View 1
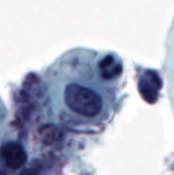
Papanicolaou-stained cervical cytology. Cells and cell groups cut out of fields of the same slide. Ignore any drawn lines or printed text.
Seen here: atypical squamous cells, cannot exclude HSIL (ASC-H) (category: epithelial cell abnormality, squamous).
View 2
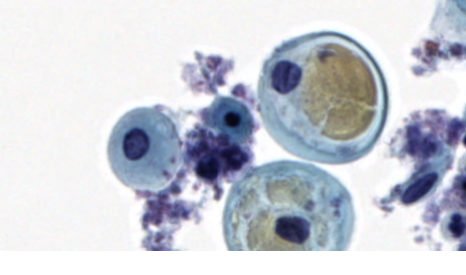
Parabasal cell(s).
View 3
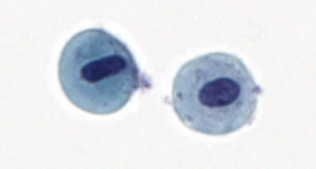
Read as atypical squamous cells, cannot exclude HSIL (ASC-H).
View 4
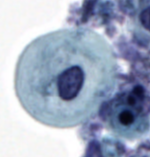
Interpretation: parabasal cell(s).
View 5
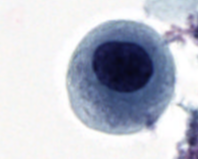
This shows HSIL.
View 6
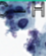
This shows HSIL.